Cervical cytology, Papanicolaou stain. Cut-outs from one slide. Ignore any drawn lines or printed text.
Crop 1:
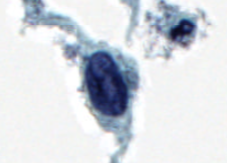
The finding here is high-grade squamous intraepithelial lesion (HSIL).
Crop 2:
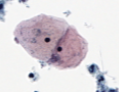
The finding here is superficial squamous cell(s).
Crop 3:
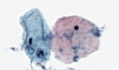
The finding here is superficial squamous cell(s).